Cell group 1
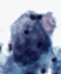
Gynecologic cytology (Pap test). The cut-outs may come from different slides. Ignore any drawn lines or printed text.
Finding: Gardnerella vaginalis
Category: organism
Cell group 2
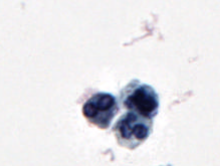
Finding: polymorphonuclear neutrophil(s)
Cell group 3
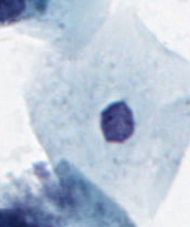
Finding: intermediate squamous cell(s)
Category: normal cellular component
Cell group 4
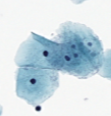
Finding: superficial squamous cell(s)
Category: normal cellular component
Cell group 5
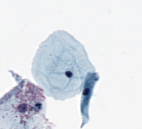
Finding: intermediate squamous cell(s)
Category: normal cellular component